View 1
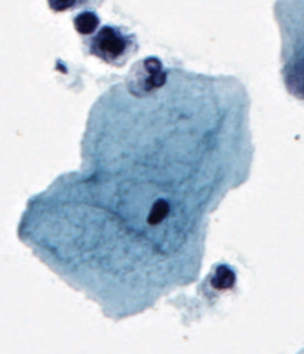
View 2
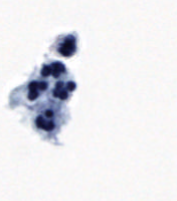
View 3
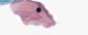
Cervical cytology, Papanicolaou stain.
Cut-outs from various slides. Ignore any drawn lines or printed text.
View 1: superficial squamous cell(s)
View 2: polymorphonuclear neutrophil(s)
View 3: superficial squamous cell(s)